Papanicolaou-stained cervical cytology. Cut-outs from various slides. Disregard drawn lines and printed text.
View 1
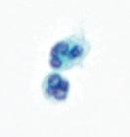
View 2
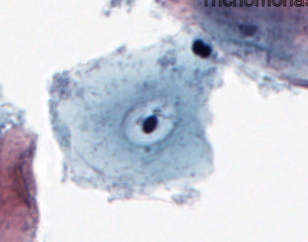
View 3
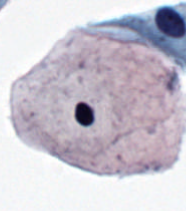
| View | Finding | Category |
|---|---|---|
| 1 | polymorphonuclear neutrophil(s) | - |
| 2 | squamous cell(s) with a perinuclear halo | - |
| 3 | superficial squamous cell(s) | normal cellular component |